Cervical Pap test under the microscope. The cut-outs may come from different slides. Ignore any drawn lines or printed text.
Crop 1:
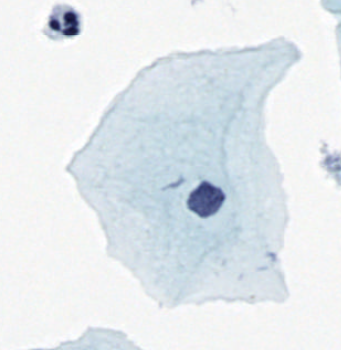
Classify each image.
Seen here: intermediate squamous cell(s) (category: normal cellular component).
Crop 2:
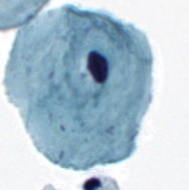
Superficial squamous cell(s). Category: normal cellular component.
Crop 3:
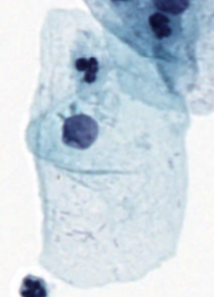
Intermediate squamous cell(s).
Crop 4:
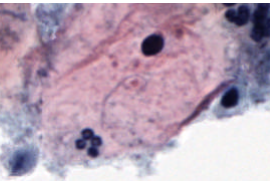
Seen here: superficial squamous cell(s) (category: normal cellular component).
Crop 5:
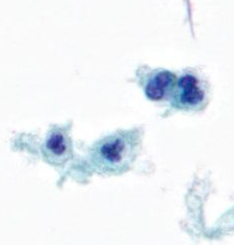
Neutrophil(s).